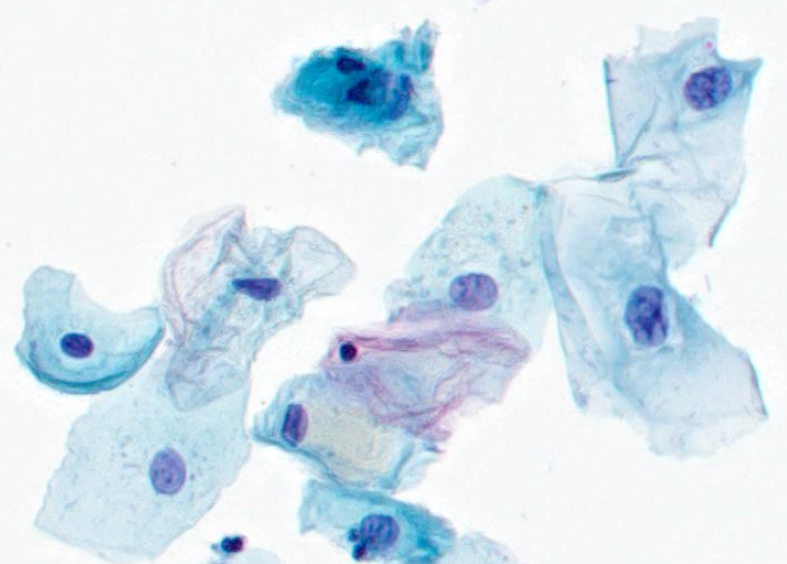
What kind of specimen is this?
Gynecologic cytology (Pap test).
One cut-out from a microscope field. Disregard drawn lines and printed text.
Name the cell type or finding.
Read as intermediate squamous cell(s).